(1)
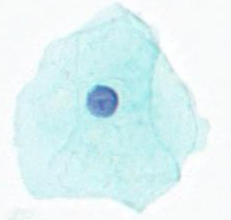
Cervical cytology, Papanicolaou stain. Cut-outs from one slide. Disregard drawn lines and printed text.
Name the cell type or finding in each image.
Seen here: intermediate squamous cell(s) (category: normal cellular component).
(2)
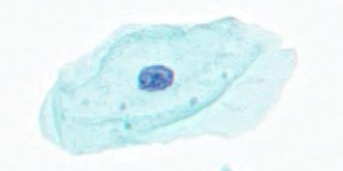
The finding here is intermediate squamous cell(s).
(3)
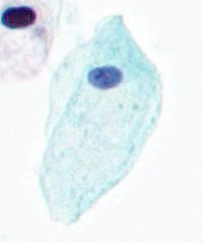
This shows intermediate squamous cell(s).